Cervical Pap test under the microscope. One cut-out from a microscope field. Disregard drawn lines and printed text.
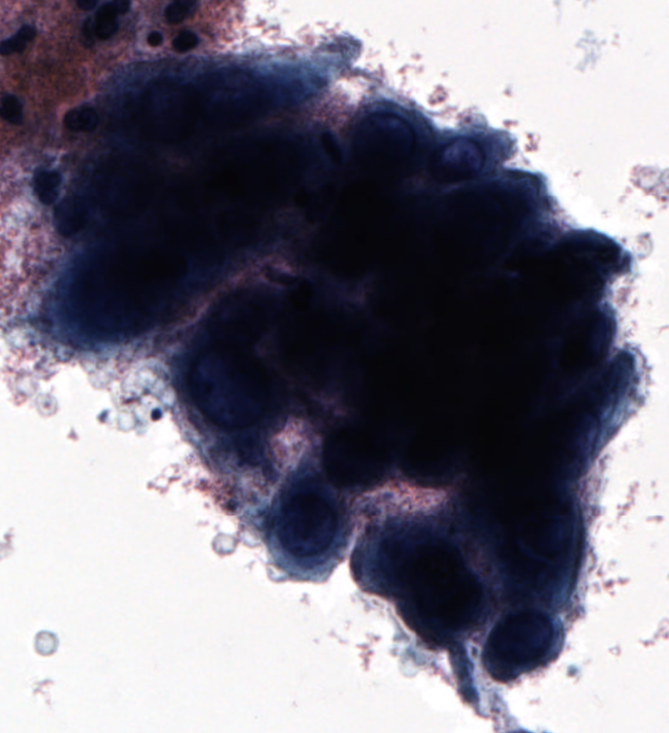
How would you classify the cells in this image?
Interpretation: cell(s) infected with herpes simplex virus (HSV).